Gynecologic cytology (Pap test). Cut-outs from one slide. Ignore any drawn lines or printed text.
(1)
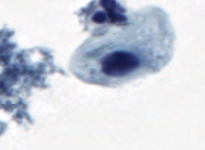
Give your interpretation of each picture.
Intermediate squamous cell(s). Category: normal cellular component.
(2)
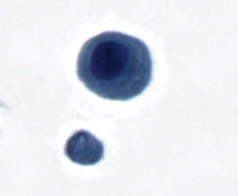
Parabasal cell(s). Category: normal cellular component.
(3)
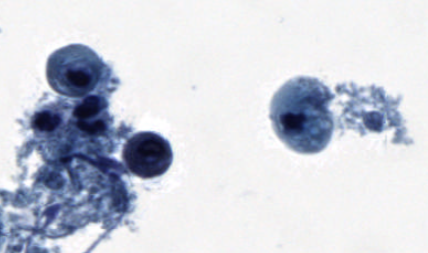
Interpretation: parabasal cell(s).
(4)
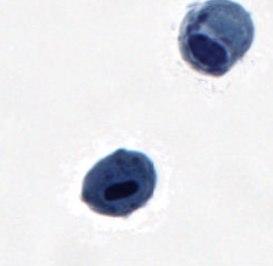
Interpretation: parabasal cell(s).
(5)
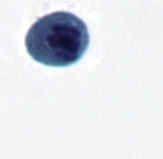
This shows parabasal cell(s).
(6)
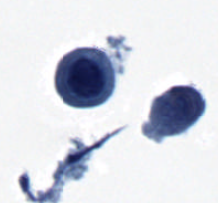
Seen here: parabasal cell(s) (category: normal cellular component).
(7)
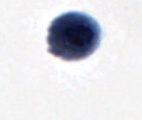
This shows basal cell(s).
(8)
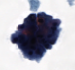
Endocervical cell(s).